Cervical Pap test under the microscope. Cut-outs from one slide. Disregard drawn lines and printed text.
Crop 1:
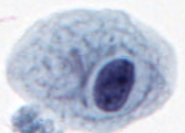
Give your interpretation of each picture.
Read as ASC-US.
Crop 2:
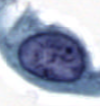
Seen here: ASC-H (category: epithelial cell abnormality, squamous).
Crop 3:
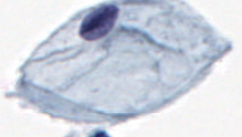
The finding here is intermediate squamous cell(s).
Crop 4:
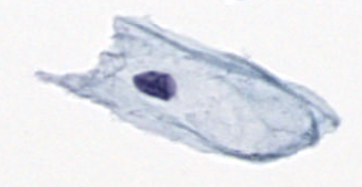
Intermediate squamous cell(s). Category: normal cellular component.
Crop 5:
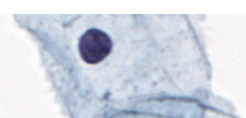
Intermediate squamous cell(s). Category: normal cellular component.
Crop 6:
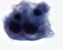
LSIL.